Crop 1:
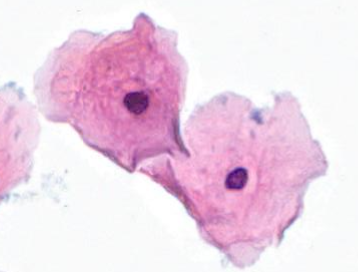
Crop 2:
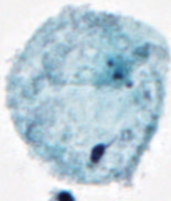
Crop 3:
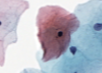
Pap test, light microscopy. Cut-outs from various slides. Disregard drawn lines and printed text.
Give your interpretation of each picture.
Crop 1: superficial squamous cell(s)
Crop 2: superficial squamous cell(s)
Crop 3: superficial squamous cell(s)